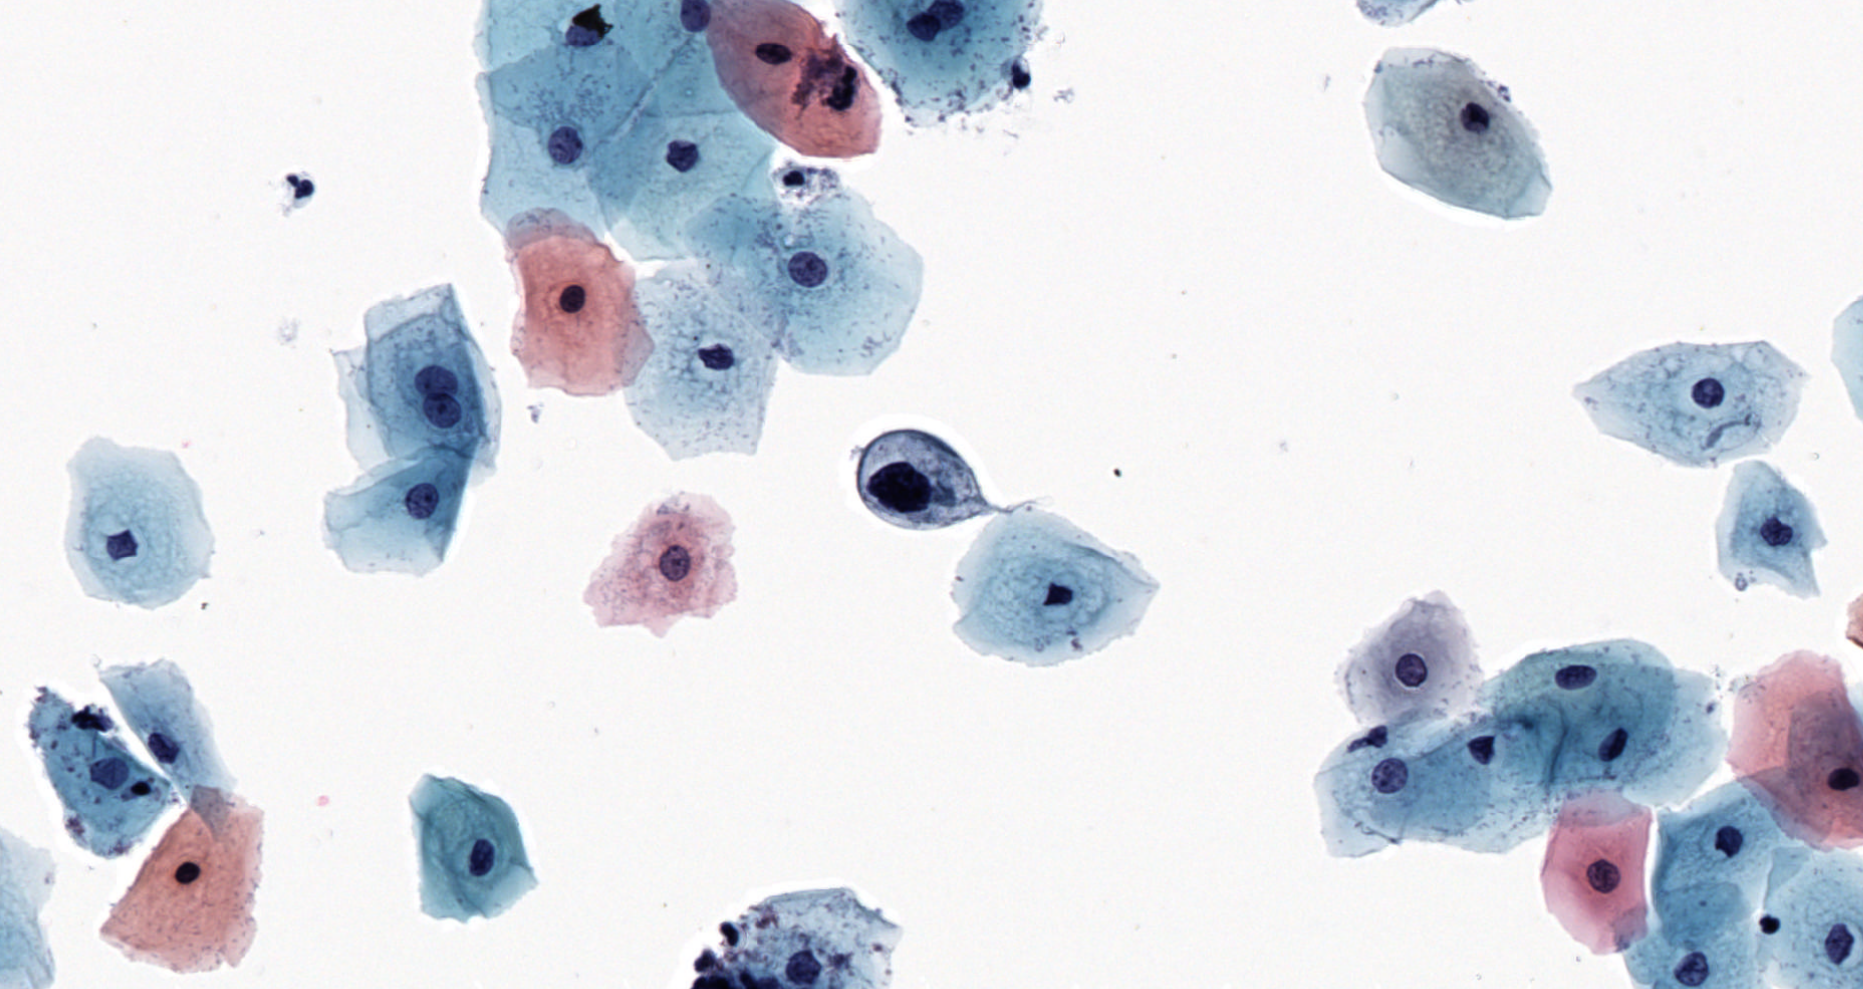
Papanicolaou-stained cervical cytology.
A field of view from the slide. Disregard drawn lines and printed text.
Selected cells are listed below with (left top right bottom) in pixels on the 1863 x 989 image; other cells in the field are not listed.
Superficial squamous cell(s) at (84 749 294 980)
Superficial squamous cell(s) at (457 193 687 415)
ASC-H at (802 407 1083 561)
Superficial squamous cell(s) at (1291 14 1574 249)
Intermediate squamous cell(s) at (1537 306 1841 478)